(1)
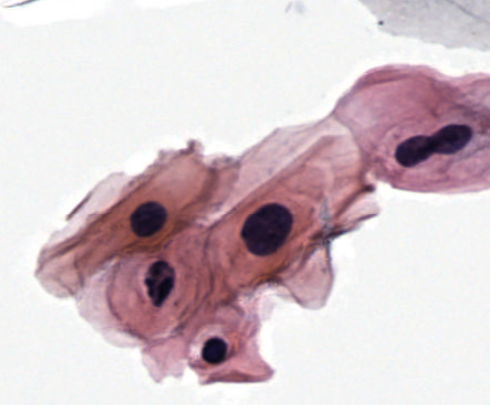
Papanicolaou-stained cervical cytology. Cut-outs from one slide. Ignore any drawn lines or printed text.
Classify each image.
This shows LSIL.
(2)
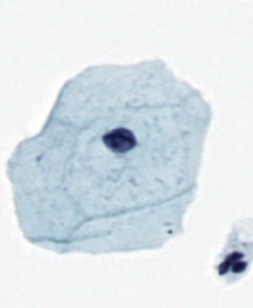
Interpretation: intermediate squamous cell(s).
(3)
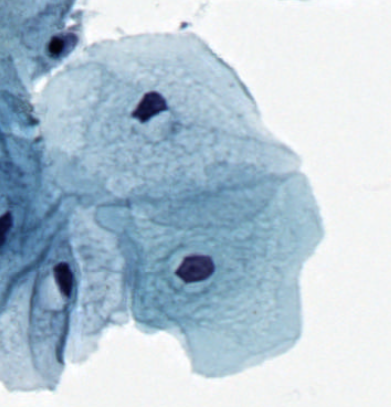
The finding here is intermediate squamous cell(s).
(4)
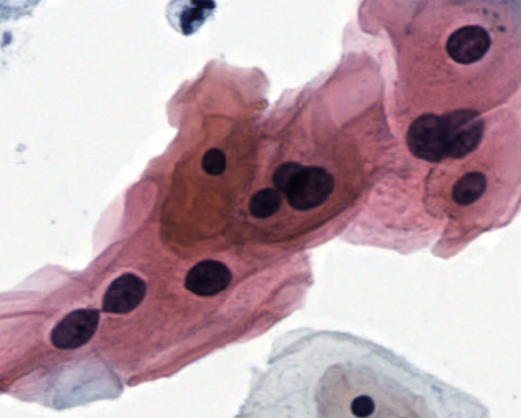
Read as ASC-US.
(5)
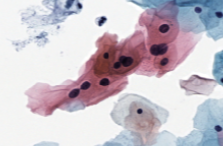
Interpretation: ASC-US.
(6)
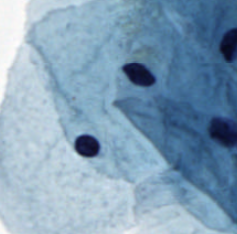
Intermediate squamous cell(s).